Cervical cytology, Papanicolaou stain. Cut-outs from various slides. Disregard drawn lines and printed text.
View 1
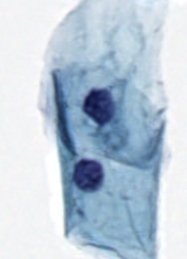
Finding: intermediate squamous cell(s)
Category: normal cellular component
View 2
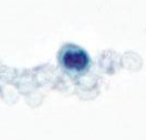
Finding: polymorphonuclear neutrophil(s)
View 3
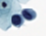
Finding: parabasal cell(s)
Category: normal cellular component
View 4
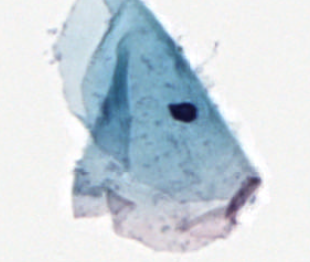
Finding: superficial squamous cell(s)
Category: normal cellular component